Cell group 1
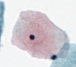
Pap test, light microscopy.
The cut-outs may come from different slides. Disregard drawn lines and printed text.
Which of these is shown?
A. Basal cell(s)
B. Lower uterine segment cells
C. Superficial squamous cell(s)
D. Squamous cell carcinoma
C. Superficial squamous cell(s)
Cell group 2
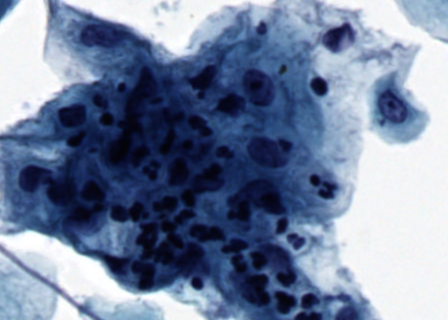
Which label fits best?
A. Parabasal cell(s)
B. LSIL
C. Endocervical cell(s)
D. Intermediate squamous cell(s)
D. Intermediate squamous cell(s)